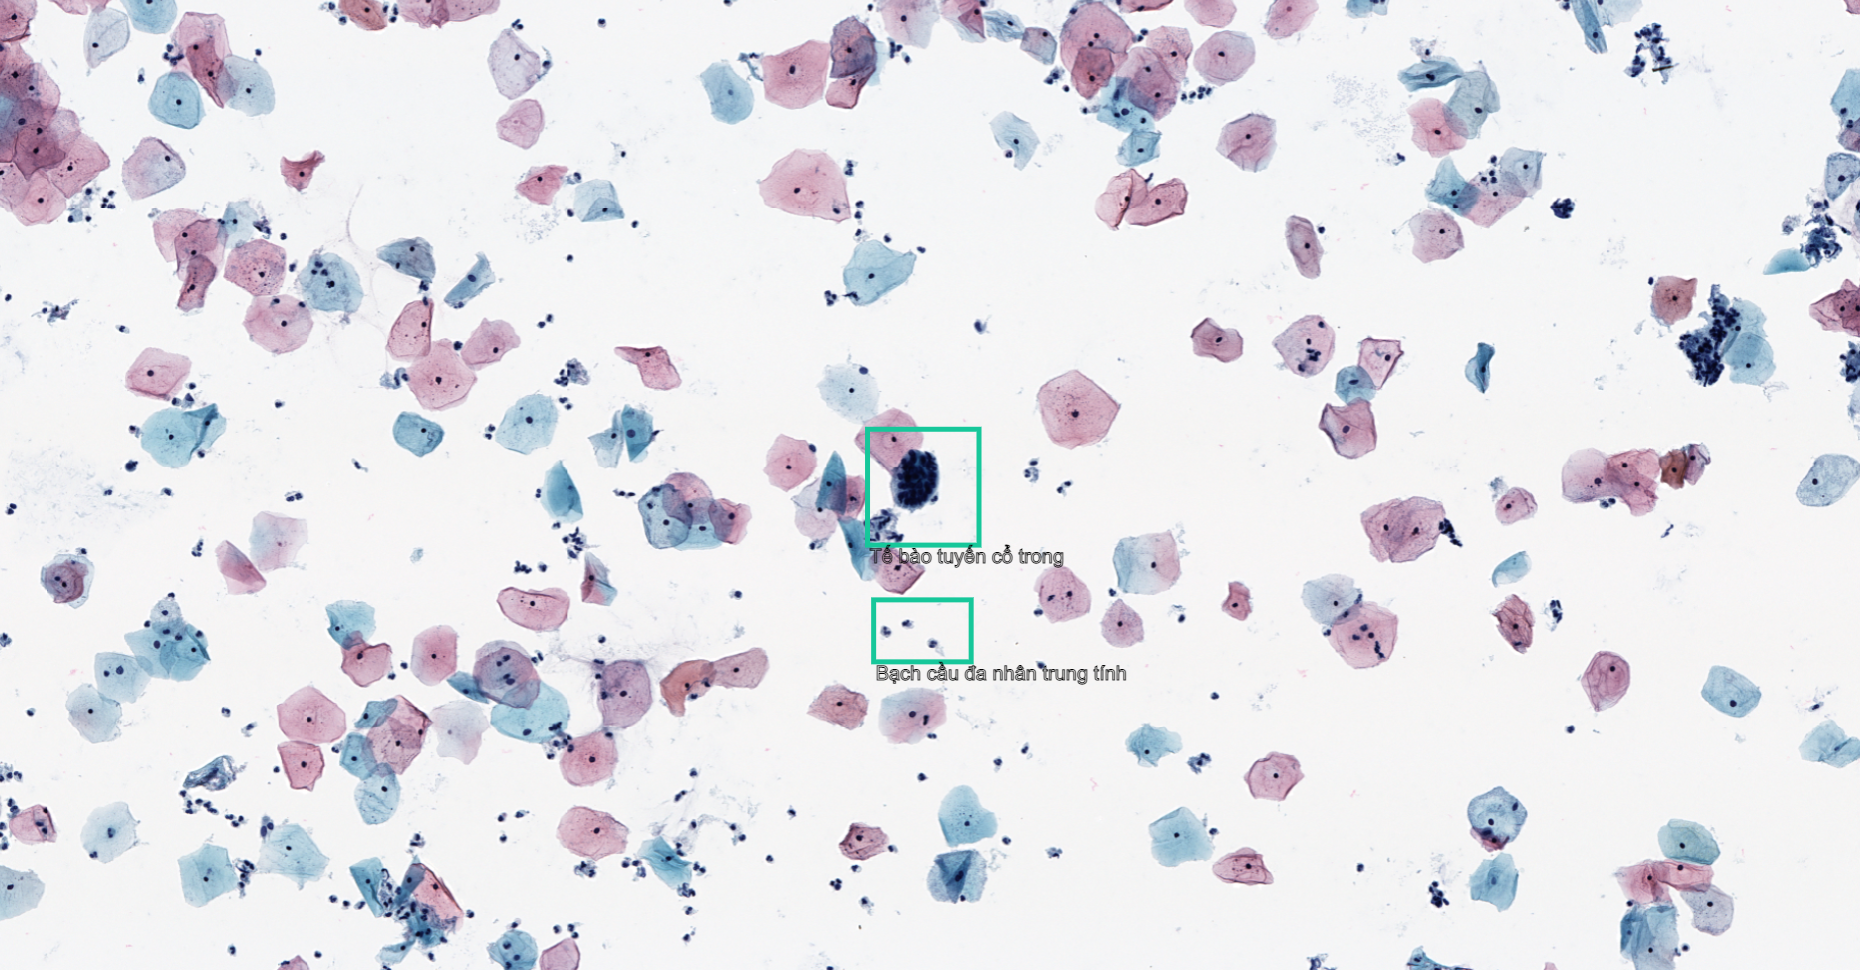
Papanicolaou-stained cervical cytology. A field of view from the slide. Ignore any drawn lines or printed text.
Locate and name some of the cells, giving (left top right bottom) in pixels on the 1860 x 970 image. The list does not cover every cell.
1. Polymorphonuclear neutrophil(s): (20 702 53 734)
2. Polymorphonuclear neutrophil(s): (271 488 319 525)
3. Polymorphonuclear neutrophil(s): (800 860 903 932)
4. Polymorphonuclear neutrophil(s): (819 281 857 322)
5. Endocervical glandular cell(s): (868 429 979 545)
6. Polymorphonuclear neutrophil(s): (874 600 971 662)
7. Polymorphonuclear neutrophil(s): (1025 598 1058 630)